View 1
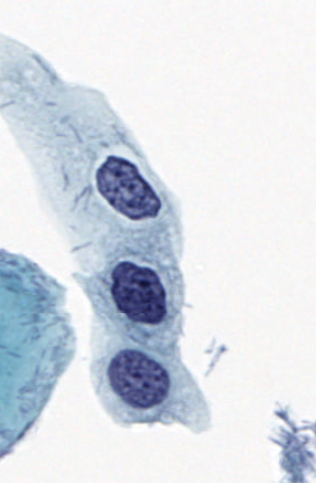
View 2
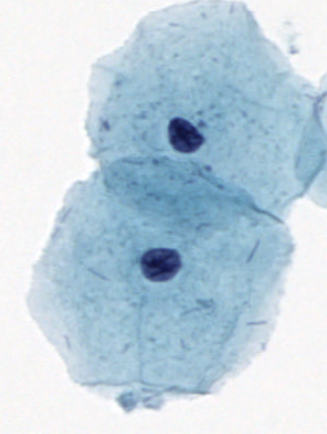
Pap test, light microscopy.
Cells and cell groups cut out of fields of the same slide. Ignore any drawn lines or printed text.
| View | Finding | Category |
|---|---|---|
| 1 | ASC-H | epithelial cell abnormality, squamous |
| 2 | intermediate squamous cell(s) | normal cellular component |